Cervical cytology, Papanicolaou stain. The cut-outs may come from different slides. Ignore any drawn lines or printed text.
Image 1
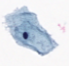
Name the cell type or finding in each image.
Superficial squamous cell(s). Category: normal cellular component.
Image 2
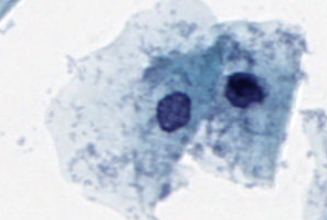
The finding here is intermediate squamous cell(s).
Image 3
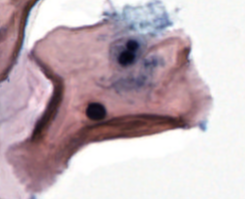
This shows superficial squamous cell(s).
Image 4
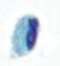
Interpretation: neutrophil(s).
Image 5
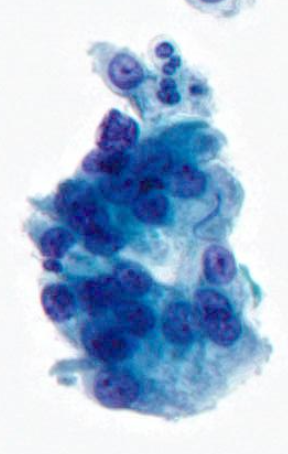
This shows endocervical glandular cell(s).
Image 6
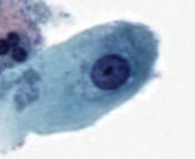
Squamous metaplasia. Category: non-neoplastic finding.